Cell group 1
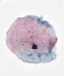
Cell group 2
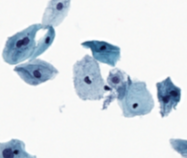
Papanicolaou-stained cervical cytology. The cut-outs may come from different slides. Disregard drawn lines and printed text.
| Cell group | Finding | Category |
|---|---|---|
| 1 | superficial squamous cell(s) | normal cellular component |
| 2 | intermediate squamous cell(s) | normal cellular component |